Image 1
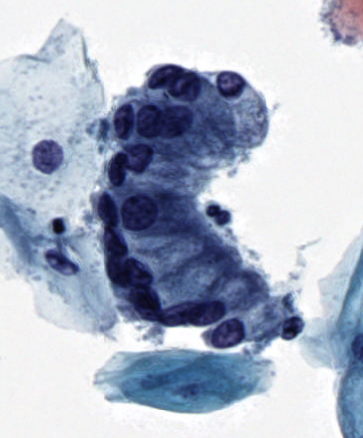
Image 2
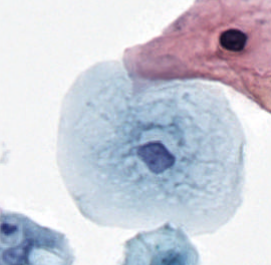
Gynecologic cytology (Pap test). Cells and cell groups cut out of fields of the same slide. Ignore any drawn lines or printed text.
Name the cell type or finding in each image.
Image 1: endocervical cell(s)
Image 2: intermediate squamous cell(s)